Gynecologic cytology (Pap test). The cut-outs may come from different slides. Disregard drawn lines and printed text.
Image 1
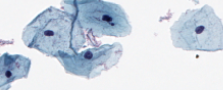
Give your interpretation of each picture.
Seen here: intermediate squamous cell(s) (category: normal cellular component).
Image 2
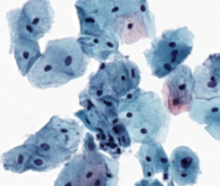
Read as intermediate squamous cell(s).
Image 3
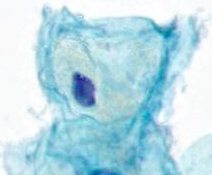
Seen here: superficial squamous cell(s) (category: normal cellular component).
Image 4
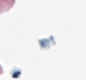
Interpretation: Trichomonas vaginalis.